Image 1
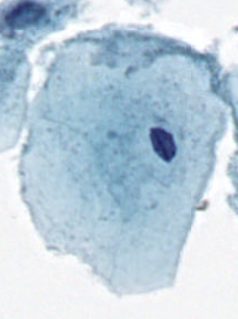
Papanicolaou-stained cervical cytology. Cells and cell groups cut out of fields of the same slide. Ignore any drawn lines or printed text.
Finding: intermediate squamous cell(s)
Category: normal cellular component
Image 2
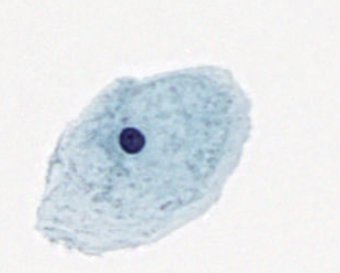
Finding: superficial squamous cell(s)
Category: normal cellular component
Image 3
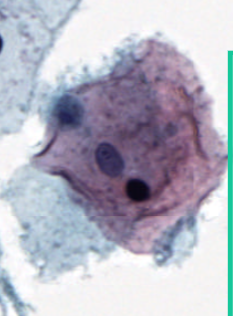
Finding: Gardnerella vaginalis
Category: organism
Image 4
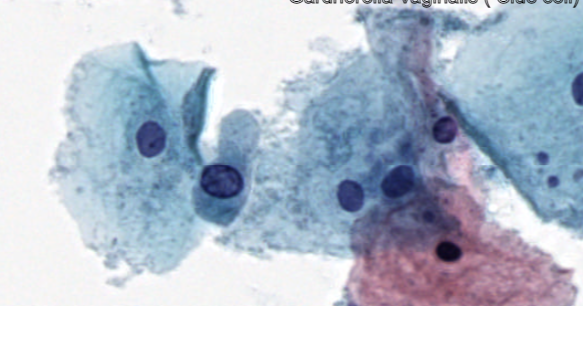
Finding: Gardnerella vaginalis
Category: organism
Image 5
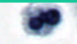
Finding: polymorphonuclear neutrophil(s)
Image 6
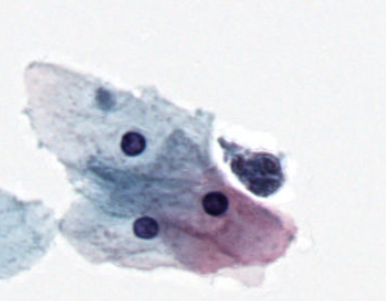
Finding: Gardnerella vaginalis
Category: organism